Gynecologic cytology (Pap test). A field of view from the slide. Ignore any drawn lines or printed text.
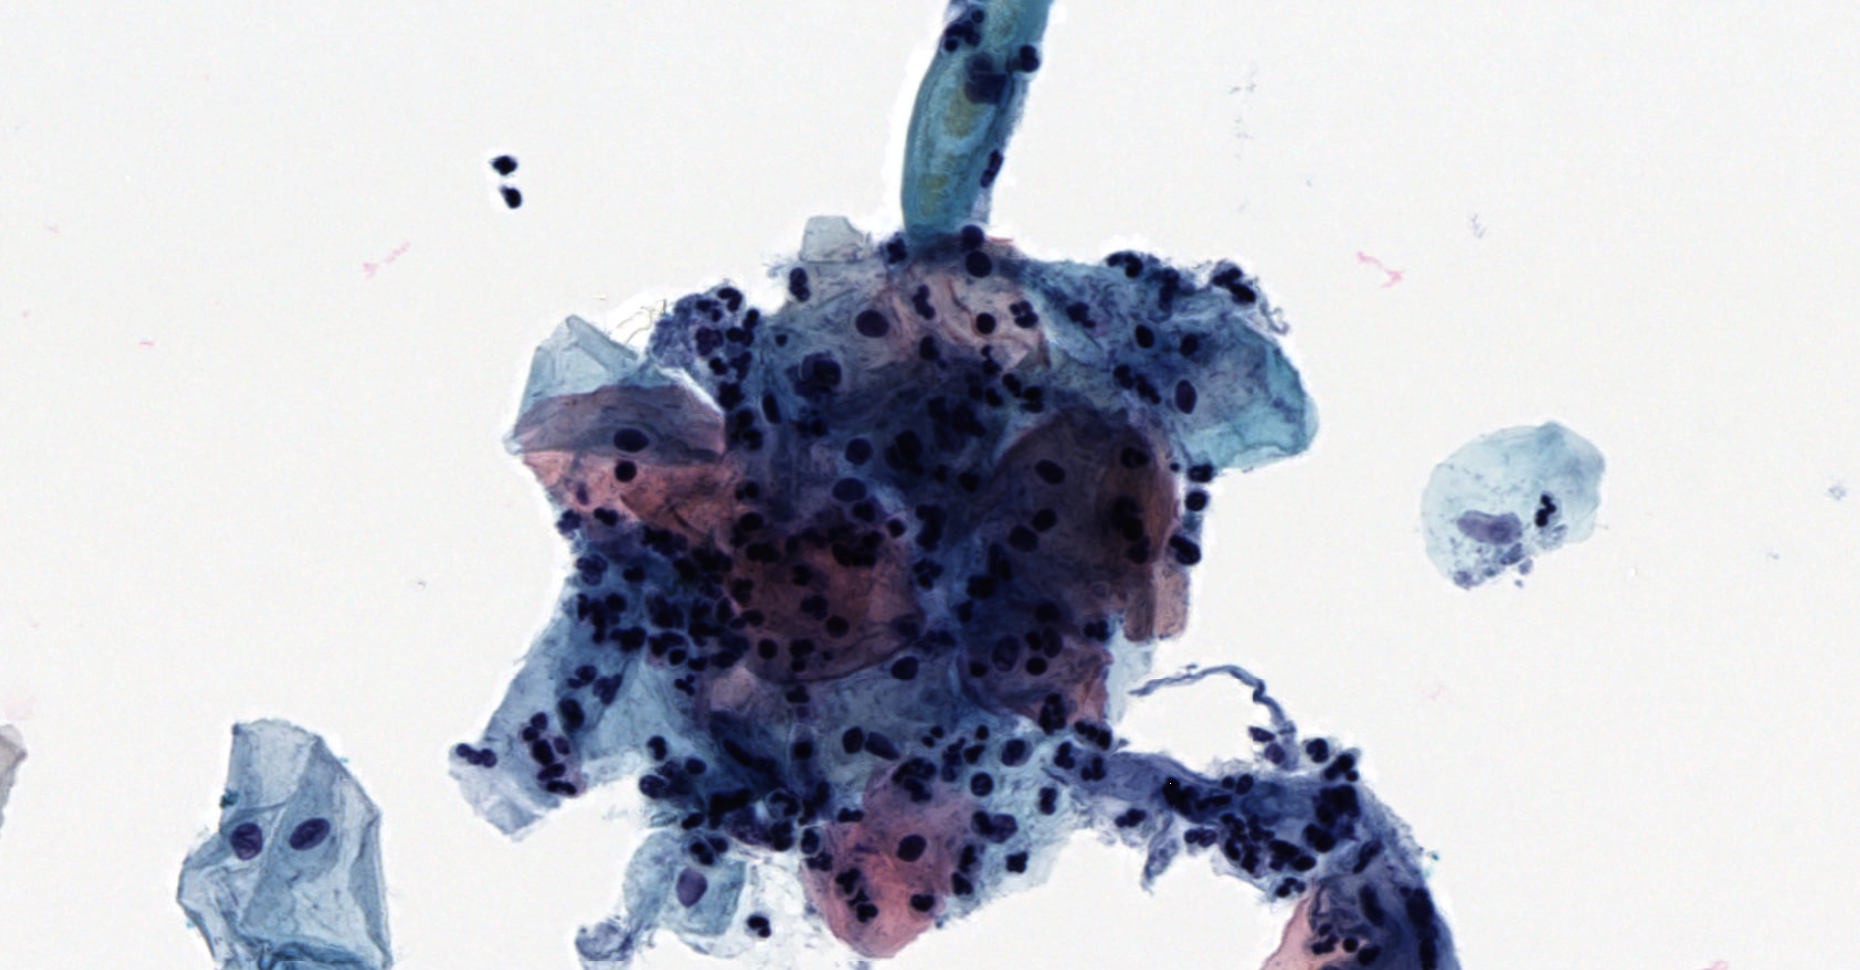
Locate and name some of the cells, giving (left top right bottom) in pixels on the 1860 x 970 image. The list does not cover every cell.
Intermediate squamous cell(s) at (581 809 782 963)
Intermediate squamous cell(s) at (1407 392 1689 606)